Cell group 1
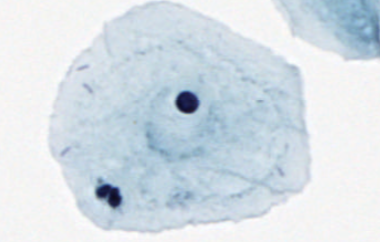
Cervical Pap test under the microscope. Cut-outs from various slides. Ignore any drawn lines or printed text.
Superficial squamous cell(s).
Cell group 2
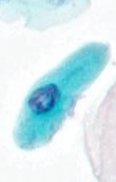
Seen here: squamous metaplasia (category: non-neoplastic finding).
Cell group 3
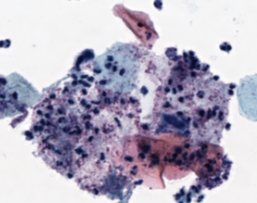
Interpretation: shift in flora suggestive of bacterial vaginosis.
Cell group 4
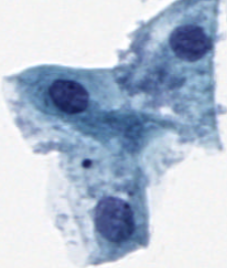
Seen here: intermediate squamous cell(s) (category: normal cellular component).